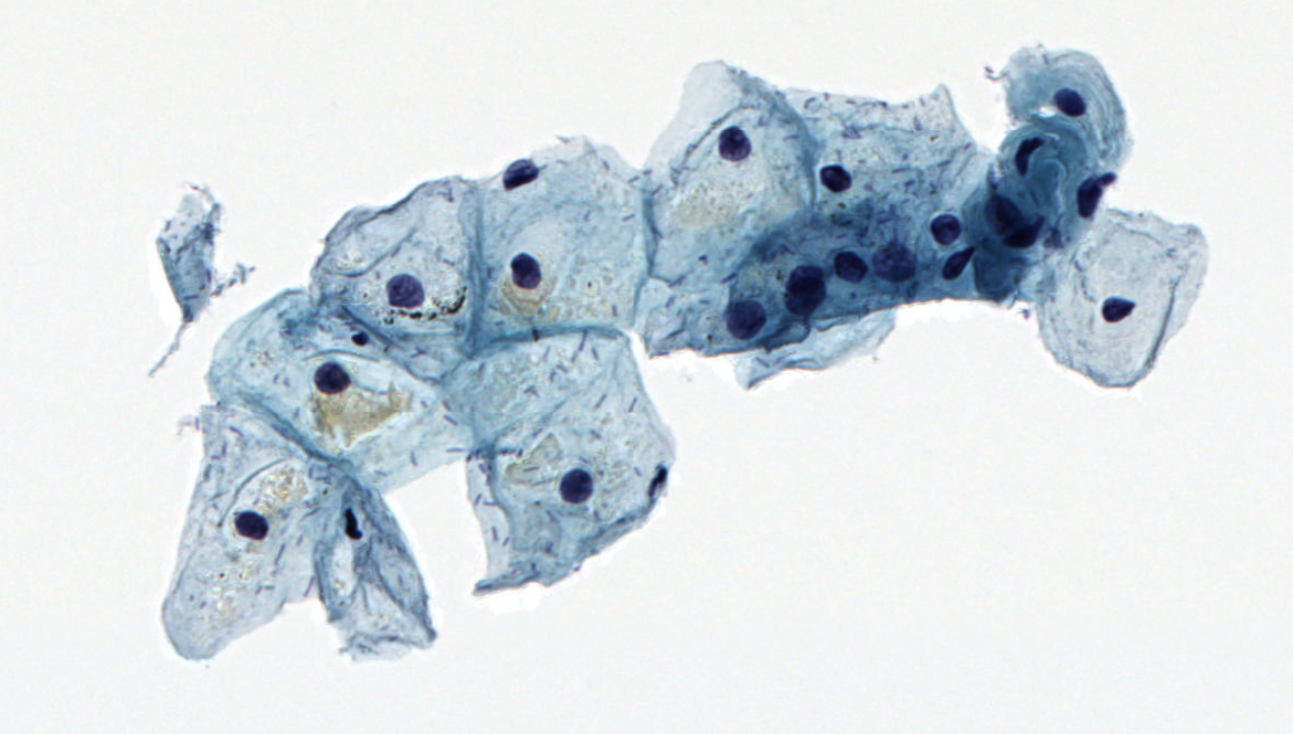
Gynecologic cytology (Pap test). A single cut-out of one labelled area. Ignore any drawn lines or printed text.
Seen here: intermediate squamous cell(s) (category: normal cellular component).